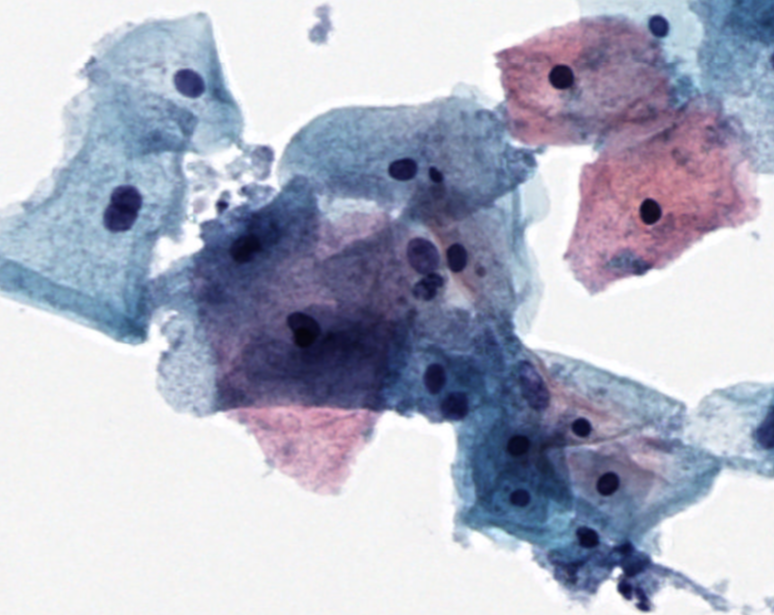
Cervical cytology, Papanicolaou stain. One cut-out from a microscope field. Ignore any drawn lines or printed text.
{"finding": "Gardnerella vaginalis", "category": "organism"}